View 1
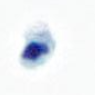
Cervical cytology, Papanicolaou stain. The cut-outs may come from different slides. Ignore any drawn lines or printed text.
Interpretation: neutrophil(s).
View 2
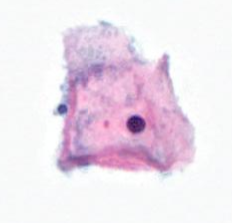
The finding here is superficial squamous cell(s).
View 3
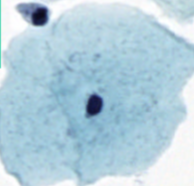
Read as superficial squamous cell(s).
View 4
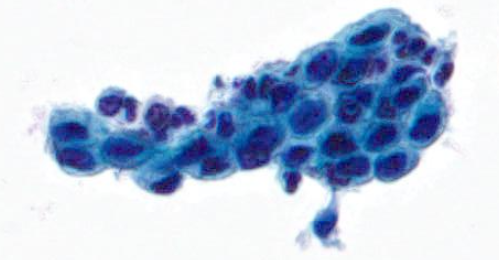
Interpretation: ASC-H.